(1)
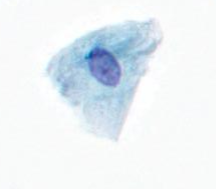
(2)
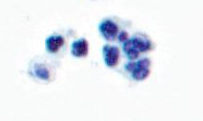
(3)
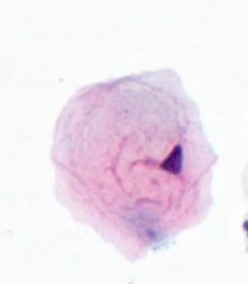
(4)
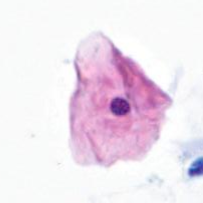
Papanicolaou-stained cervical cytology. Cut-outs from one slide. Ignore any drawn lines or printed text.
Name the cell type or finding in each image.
Image 1: intermediate squamous cell(s)
Image 2: polymorphonuclear neutrophil(s)
Image 3: superficial squamous cell(s)
Image 4: superficial squamous cell(s)